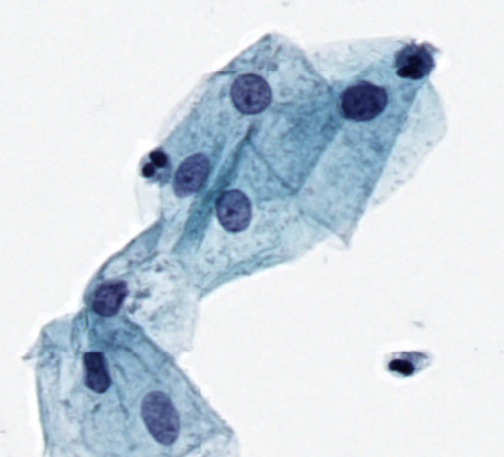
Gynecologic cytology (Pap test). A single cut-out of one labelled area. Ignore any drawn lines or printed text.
Finding: intermediate squamous cell(s)
Category: normal cellular component